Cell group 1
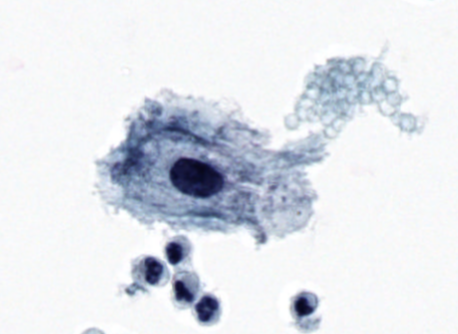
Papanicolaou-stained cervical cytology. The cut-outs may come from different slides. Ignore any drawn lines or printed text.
This shows LSIL.
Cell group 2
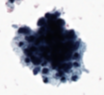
The finding here is polymorphonuclear neutrophil(s).
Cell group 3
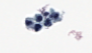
This shows polymorphonuclear neutrophil(s).